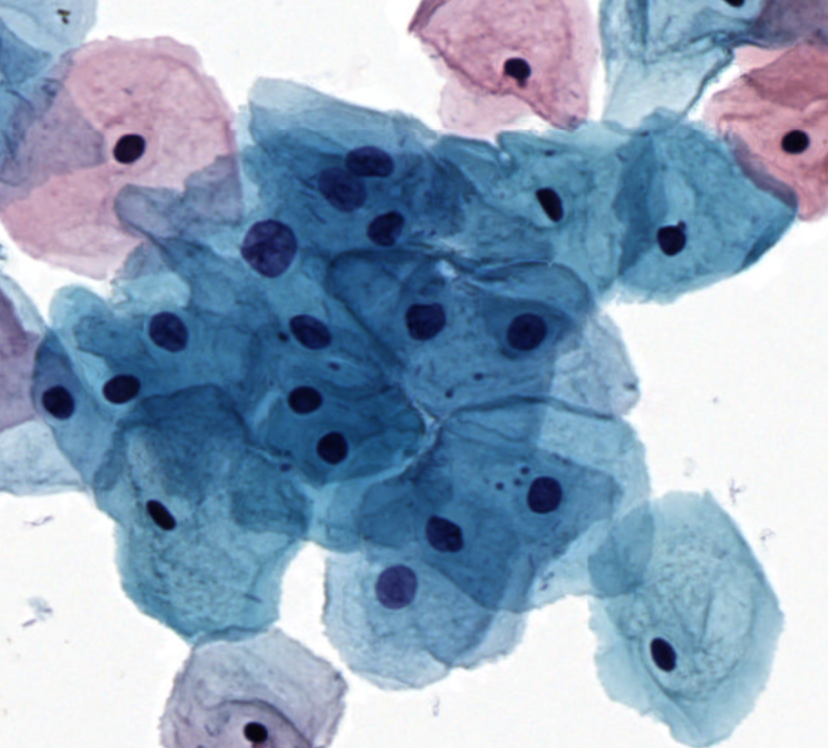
Cervical cytology, Papanicolaou stain.
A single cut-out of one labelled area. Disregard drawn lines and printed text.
The finding here is intermediate squamous cell(s).